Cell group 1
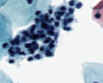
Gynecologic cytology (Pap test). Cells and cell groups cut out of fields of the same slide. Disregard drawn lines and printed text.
Read as neutrophil(s).
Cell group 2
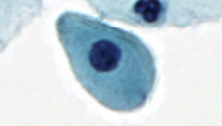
Squamous metaplasia.
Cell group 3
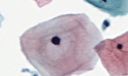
Intermediate squamous cell(s). Category: normal cellular component.
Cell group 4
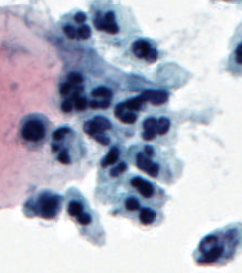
Read as neutrophil(s).
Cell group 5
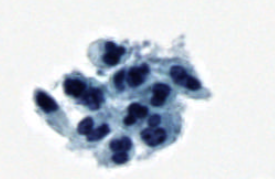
This shows neutrophil(s).
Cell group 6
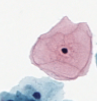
This shows superficial squamous cell(s).